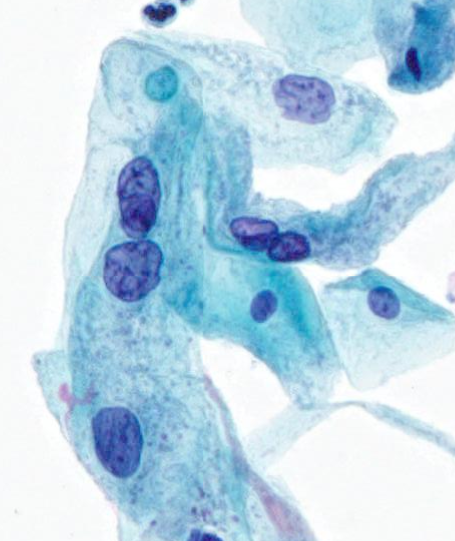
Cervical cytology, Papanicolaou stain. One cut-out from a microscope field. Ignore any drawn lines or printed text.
Read as LSIL.